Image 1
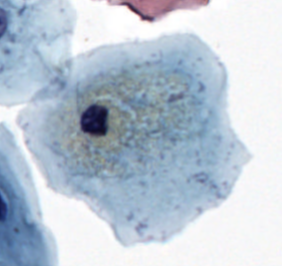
Cervical cytology, Papanicolaou stain.
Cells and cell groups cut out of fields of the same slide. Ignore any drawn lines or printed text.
Finding: superficial squamous cell(s)
Category: normal cellular component
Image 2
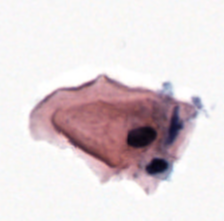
Finding: ASC-US
Category: epithelial cell abnormality, squamous
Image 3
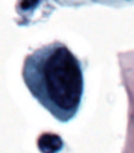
Finding: HSIL
Category: epithelial cell abnormality, squamous
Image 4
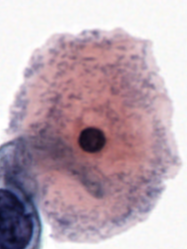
Finding: superficial squamous cell(s)
Category: normal cellular component